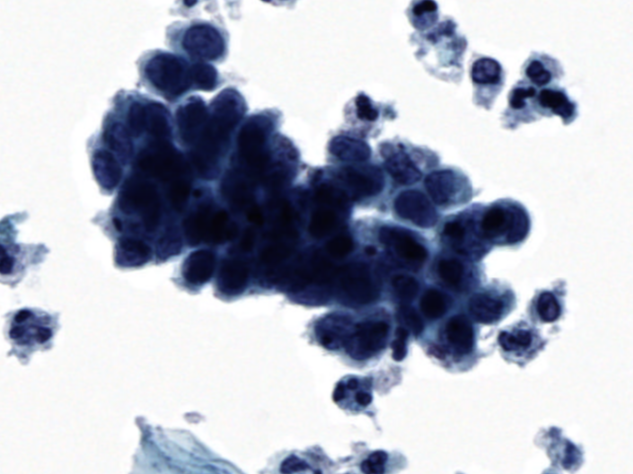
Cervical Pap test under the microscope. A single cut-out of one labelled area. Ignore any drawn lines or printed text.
Interpretation: atypical squamous cells, cannot exclude HSIL (ASC-H).